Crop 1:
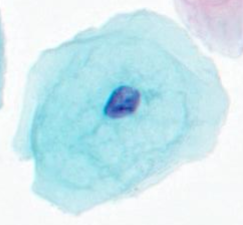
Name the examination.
Cervical Pap test under the microscope.
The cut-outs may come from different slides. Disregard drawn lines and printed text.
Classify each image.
The finding here is intermediate squamous cell(s).
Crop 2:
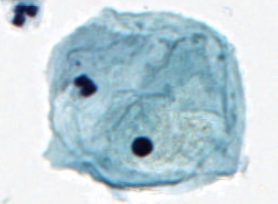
Intermediate squamous cell(s).